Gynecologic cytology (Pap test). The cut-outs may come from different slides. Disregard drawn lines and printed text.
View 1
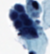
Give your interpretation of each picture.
Endocervical glandular cell(s). Category: normal cellular component.
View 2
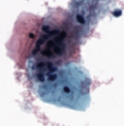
Interpretation: Gardnerella vaginalis (shift in flora suggestive of bacterial vaginosis).
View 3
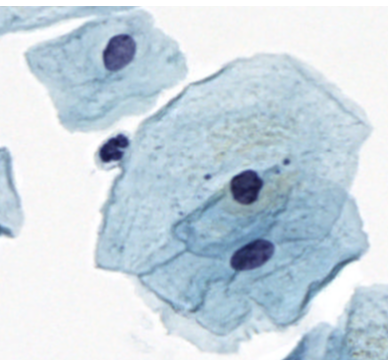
Read as intermediate squamous cell(s).
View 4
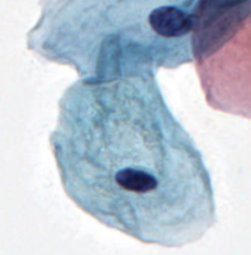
Superficial squamous cell(s).
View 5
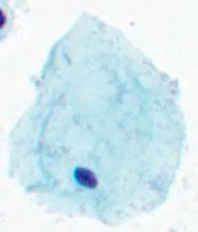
The finding here is superficial squamous cell(s).
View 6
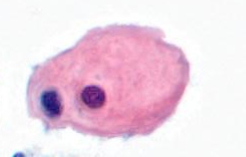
Superficial squamous cell(s). Category: normal cellular component.